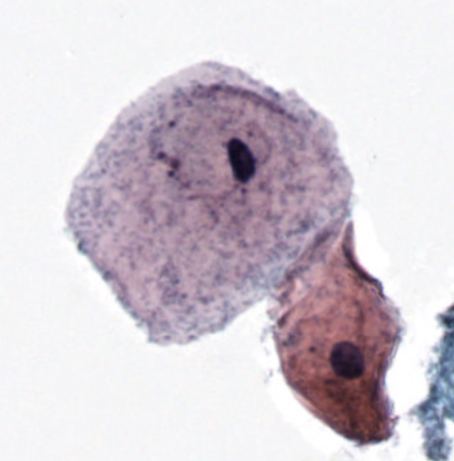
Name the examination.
Cervical cytology, Papanicolaou stain.
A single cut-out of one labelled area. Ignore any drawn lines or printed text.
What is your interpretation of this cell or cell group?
Read as superficial squamous cell(s).